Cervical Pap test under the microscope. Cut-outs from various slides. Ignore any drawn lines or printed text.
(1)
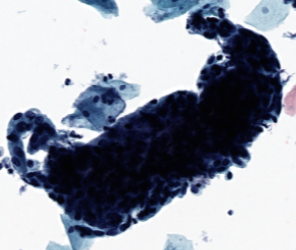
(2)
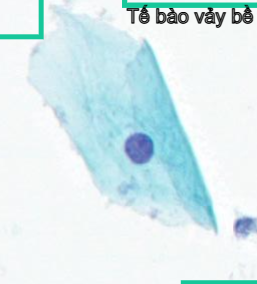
Image 1: endocervical cell(s)
Image 2: intermediate squamous cell(s)